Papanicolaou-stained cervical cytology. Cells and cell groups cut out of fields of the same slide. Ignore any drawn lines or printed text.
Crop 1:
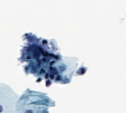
Finding: polymorphonuclear neutrophil(s)
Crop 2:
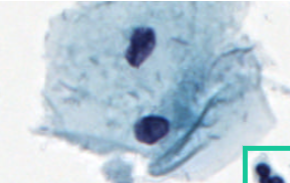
Finding: intermediate squamous cell(s)
Category: normal cellular component